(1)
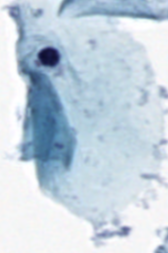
Gynecologic cytology (Pap test).
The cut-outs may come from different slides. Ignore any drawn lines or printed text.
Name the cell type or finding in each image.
Superficial squamous cell(s). Category: normal cellular component.
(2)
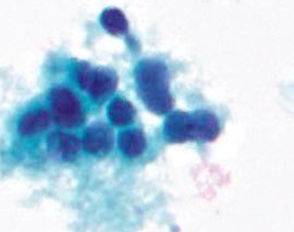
Interpretation: endocervical adenocarcinoma.
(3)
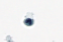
The finding here is neutrophil(s).
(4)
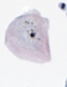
Interpretation: superficial squamous cell(s).
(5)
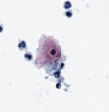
Squamous cell(s) with a perinuclear halo.